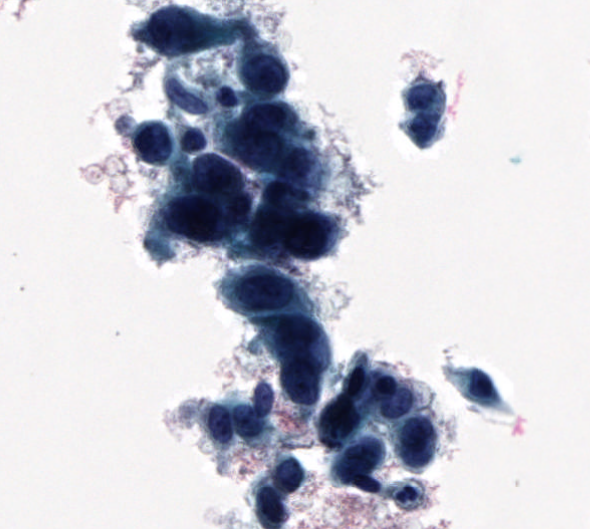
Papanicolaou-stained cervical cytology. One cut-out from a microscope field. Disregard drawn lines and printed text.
Finding: squamous cell carcinoma
Category: epithelial cell abnormality, squamous